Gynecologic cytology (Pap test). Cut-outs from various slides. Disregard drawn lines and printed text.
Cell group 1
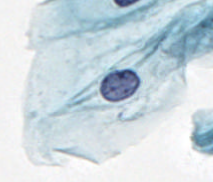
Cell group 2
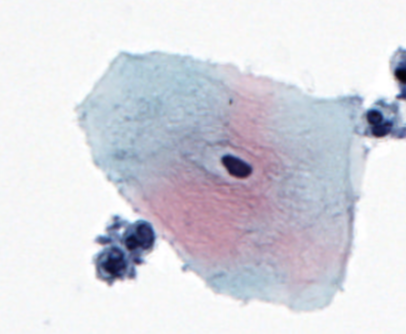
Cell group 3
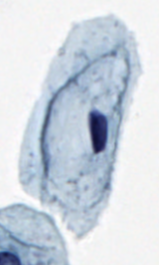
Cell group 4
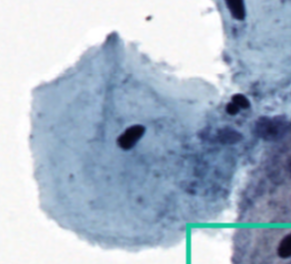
Cell group 1: intermediate squamous cell(s)
Cell group 2: superficial squamous cell(s)
Cell group 3: superficial squamous cell(s)
Cell group 4: superficial squamous cell(s)